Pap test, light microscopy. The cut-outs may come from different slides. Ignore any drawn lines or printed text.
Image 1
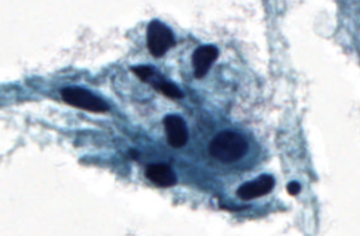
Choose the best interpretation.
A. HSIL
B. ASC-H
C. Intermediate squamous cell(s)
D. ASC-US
B. ASC-H
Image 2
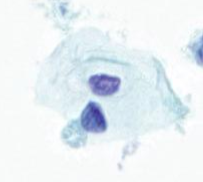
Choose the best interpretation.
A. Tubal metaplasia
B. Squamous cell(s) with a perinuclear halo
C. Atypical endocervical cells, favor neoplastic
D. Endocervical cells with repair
B. Squamous cell(s) with a perinuclear halo
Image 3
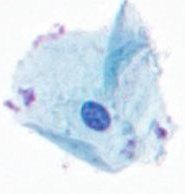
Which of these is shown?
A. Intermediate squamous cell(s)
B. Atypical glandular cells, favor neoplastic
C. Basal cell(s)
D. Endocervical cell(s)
A. Intermediate squamous cell(s)